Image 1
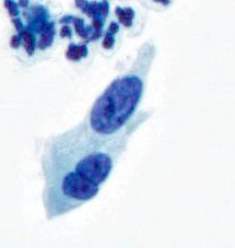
Gynecologic cytology (Pap test).
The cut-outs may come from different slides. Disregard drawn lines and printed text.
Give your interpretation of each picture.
This shows atypical endocervical cells, favor neoplastic.
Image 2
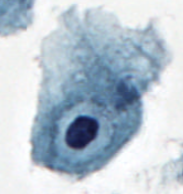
Parabasal cell(s). Category: normal cellular component.
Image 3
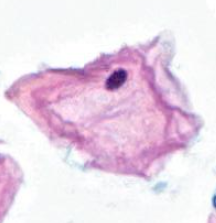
The finding here is superficial squamous cell(s).
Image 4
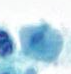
Seen here: Trichomonas vaginalis (category: organism).
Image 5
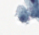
The finding here is Trichomonas vaginalis.
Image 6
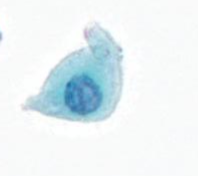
Seen here: squamous metaplasia (category: non-neoplastic finding).